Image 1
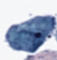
Cervical Pap test under the microscope.
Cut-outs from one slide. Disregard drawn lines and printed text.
Interpretation: Gardnerella vaginalis.
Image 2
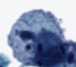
This shows Gardnerella vaginalis.
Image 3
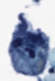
The finding here is Gardnerella vaginalis.
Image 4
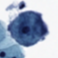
The finding here is Gardnerella vaginalis.
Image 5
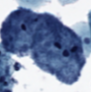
Interpretation: Gardnerella vaginalis.
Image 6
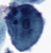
Gardnerella vaginalis. Category: organism.
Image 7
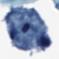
This shows Gardnerella vaginalis.
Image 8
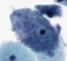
Seen here: Gardnerella vaginalis (category: organism).